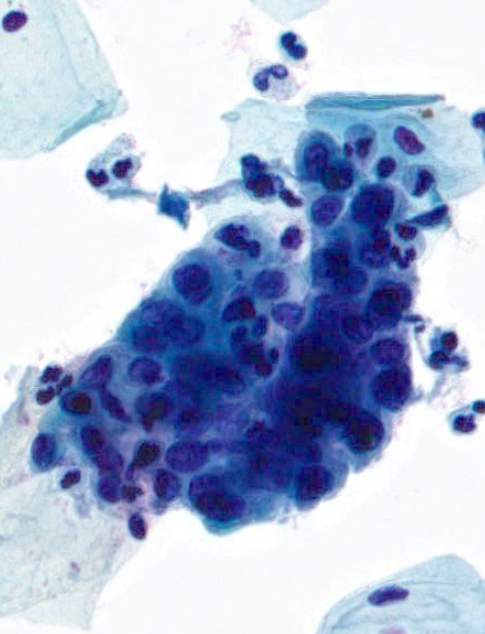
Pap test, light microscopy.
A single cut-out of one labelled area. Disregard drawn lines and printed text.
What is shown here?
Atypical squamous cells, cannot exclude HSIL (ASC-H).